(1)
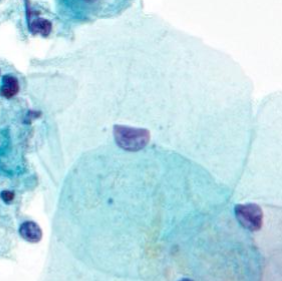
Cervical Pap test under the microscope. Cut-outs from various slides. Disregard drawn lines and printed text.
This shows intermediate squamous cell(s).
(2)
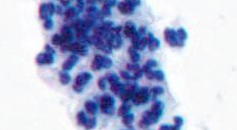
This shows neutrophil(s).
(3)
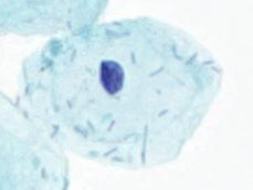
Seen here: superficial squamous cell(s) (category: normal cellular component).
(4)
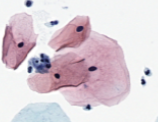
Seen here: superficial squamous cell(s) (category: normal cellular component).
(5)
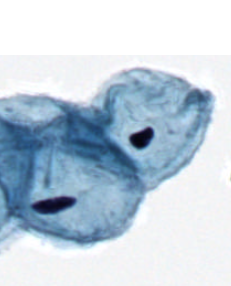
Superficial squamous cell(s).